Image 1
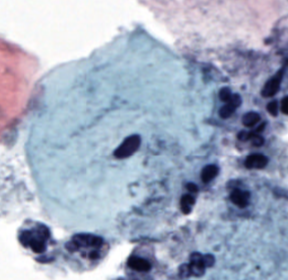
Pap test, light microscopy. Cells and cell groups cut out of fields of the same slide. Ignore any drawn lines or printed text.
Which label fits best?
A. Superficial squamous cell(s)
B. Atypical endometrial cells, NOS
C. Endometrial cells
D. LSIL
A. Superficial squamous cell(s)
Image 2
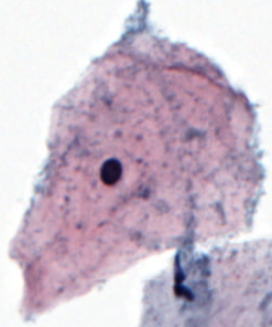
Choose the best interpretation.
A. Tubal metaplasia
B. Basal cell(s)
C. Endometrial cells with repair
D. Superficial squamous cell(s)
D. Superficial squamous cell(s)
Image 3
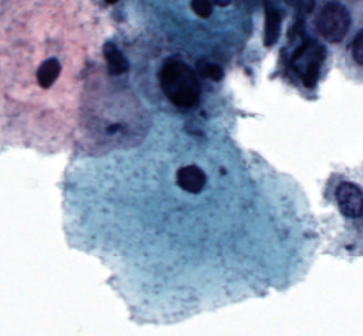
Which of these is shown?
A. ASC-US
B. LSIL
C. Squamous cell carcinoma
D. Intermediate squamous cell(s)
D. Intermediate squamous cell(s)